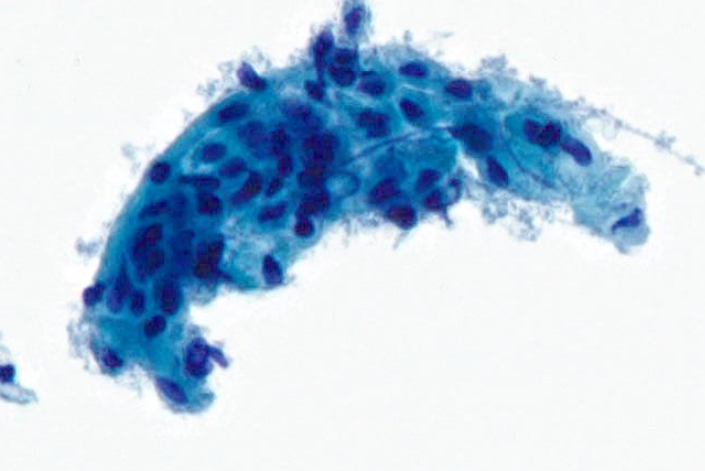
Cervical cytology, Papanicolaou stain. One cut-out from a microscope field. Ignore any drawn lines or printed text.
Read as parabasal cell(s).